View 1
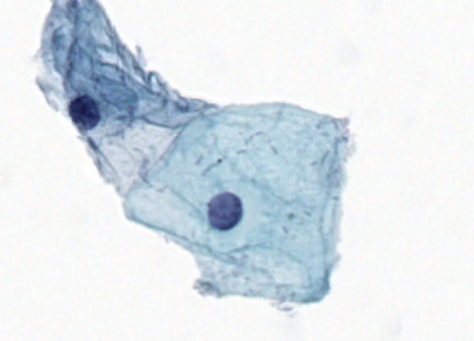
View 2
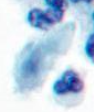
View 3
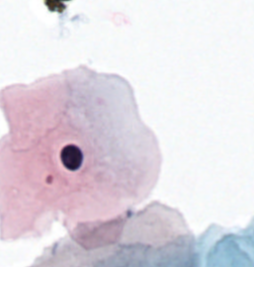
Pap test, light microscopy.
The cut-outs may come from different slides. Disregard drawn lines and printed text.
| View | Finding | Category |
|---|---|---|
| 1 | intermediate squamous cell(s) | normal cellular component |
| 2 | Trichomonas vaginalis | organism |
| 3 | superficial squamous cell(s) | normal cellular component |